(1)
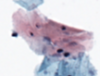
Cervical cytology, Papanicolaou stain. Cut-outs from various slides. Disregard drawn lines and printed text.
The finding here is superficial squamous cell(s).
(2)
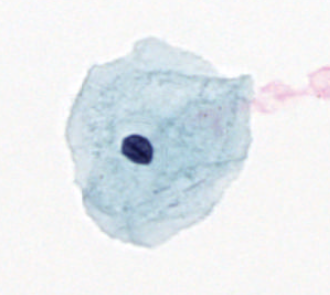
Read as intermediate squamous cell(s).
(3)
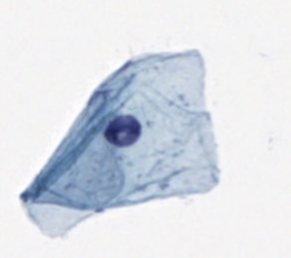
Interpretation: intermediate squamous cell(s).
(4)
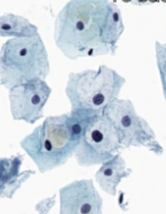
Interpretation: intermediate squamous cell(s).